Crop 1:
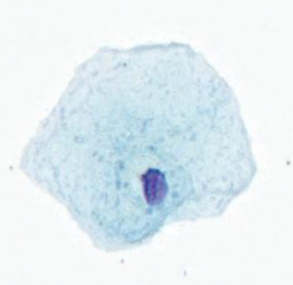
Gynecologic cytology (Pap test).
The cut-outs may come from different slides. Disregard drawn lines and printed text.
Interpretation: intermediate squamous cell(s).
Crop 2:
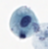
Atypical squamous cells, cannot exclude HSIL (ASC-H). Category: epithelial cell abnormality, squamous.